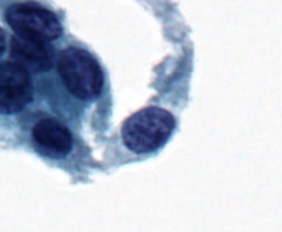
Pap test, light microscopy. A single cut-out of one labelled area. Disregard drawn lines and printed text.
{"finding": "atypical endocervical cells, NOS", "category": "epithelial cell abnormality, glandular"}